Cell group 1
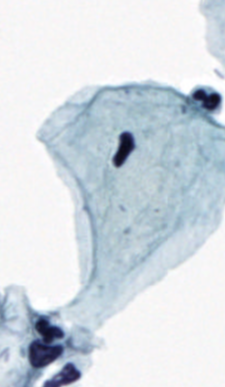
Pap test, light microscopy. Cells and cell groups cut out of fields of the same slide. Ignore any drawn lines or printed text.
The finding here is superficial squamous cell(s).
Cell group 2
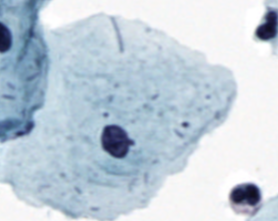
Interpretation: superficial squamous cell(s).
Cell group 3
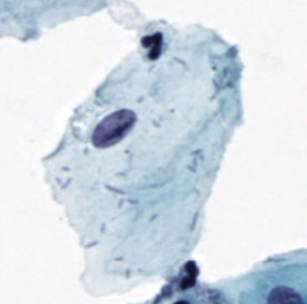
This shows intermediate squamous cell(s).
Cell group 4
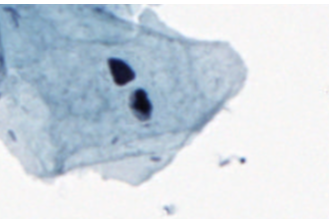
Superficial squamous cell(s).
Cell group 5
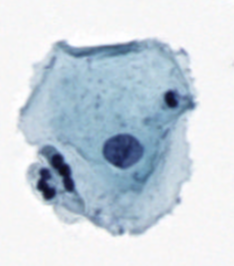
The finding here is intermediate squamous cell(s).
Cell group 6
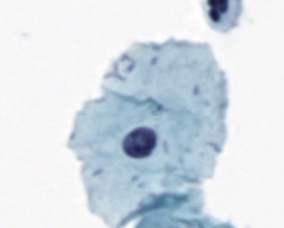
The finding here is intermediate squamous cell(s).
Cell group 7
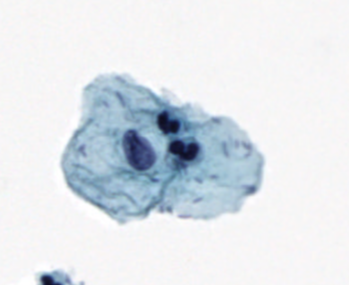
Seen here: intermediate squamous cell(s) (category: normal cellular component).
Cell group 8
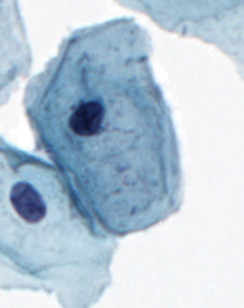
The finding here is intermediate squamous cell(s).